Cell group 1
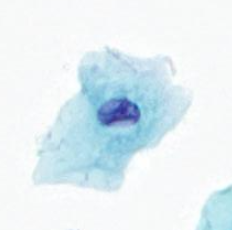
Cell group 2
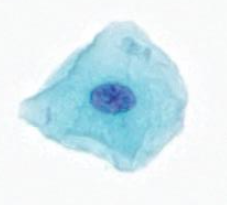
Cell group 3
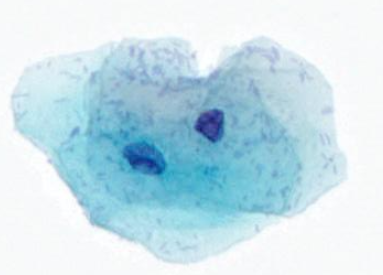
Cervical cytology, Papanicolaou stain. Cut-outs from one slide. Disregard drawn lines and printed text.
Cell group 1: intermediate squamous cell(s)
Cell group 2: intermediate squamous cell(s)
Cell group 3: intermediate squamous cell(s)